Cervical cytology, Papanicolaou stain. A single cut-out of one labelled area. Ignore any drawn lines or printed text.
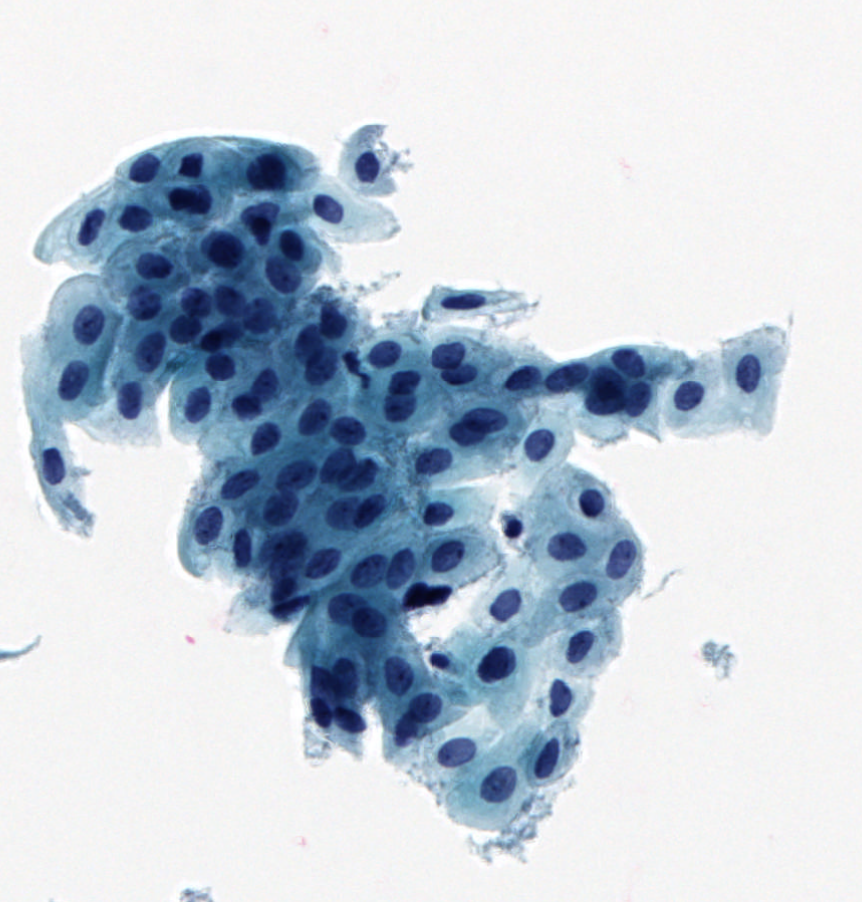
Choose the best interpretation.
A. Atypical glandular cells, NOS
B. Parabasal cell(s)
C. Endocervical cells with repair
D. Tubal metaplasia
B. Parabasal cell(s)